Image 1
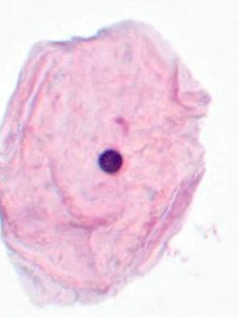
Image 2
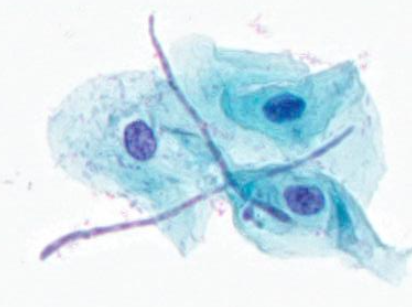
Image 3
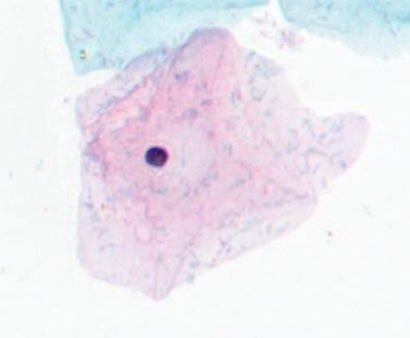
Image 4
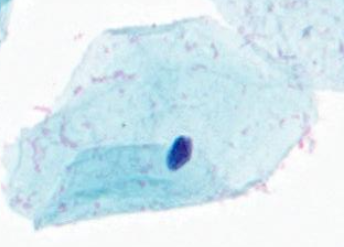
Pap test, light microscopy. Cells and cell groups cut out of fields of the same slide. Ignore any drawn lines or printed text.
{"image_1": "superficial squamous cell(s)", "image_2": "Candida spp.", "image_3": "superficial squamous cell(s)", "image_4": "superficial squamous cell(s)"}